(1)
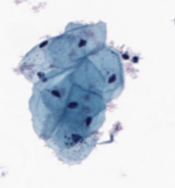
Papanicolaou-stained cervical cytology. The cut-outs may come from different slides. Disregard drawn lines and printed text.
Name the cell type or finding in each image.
The finding here is intermediate squamous cell(s).
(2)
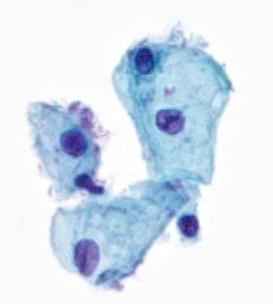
Interpretation: intermediate squamous cell(s).
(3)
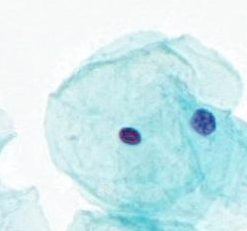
Interpretation: superficial squamous cell(s).
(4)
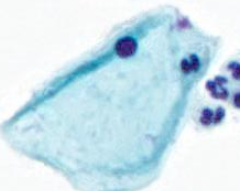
Interpretation: superficial squamous cell(s).
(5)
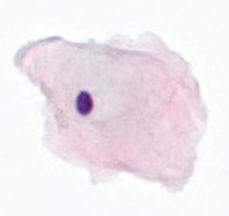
Superficial squamous cell(s).